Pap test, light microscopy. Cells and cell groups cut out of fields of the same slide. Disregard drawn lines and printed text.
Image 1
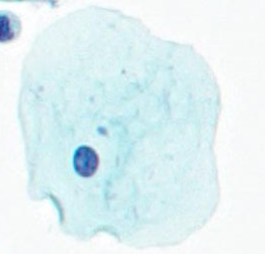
Interpretation: superficial squamous cell(s).
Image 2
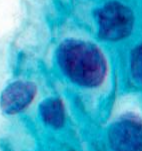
Read as low-grade squamous intraepithelial lesion (LSIL).
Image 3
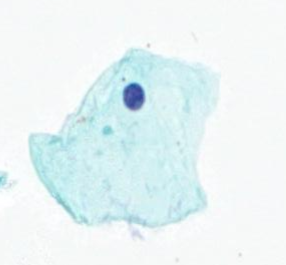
The finding here is superficial squamous cell(s).
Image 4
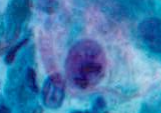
Low-grade squamous intraepithelial lesion (LSIL). Category: epithelial cell abnormality, squamous.